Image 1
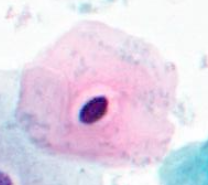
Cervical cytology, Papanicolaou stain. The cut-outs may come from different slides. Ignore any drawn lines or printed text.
Finding: superficial squamous cell(s)
Category: normal cellular component
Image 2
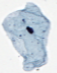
Finding: superficial squamous cell(s)
Category: normal cellular component